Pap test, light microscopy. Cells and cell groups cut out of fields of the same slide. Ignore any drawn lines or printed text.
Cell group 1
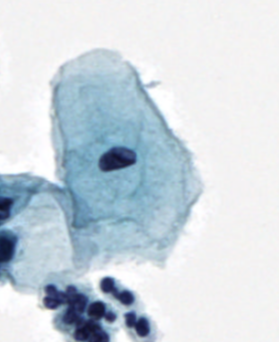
Seen here: intermediate squamous cell(s) (category: normal cellular component).
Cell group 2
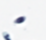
The finding here is endocervical glandular cell(s).
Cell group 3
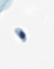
Interpretation: endocervical glandular cell(s).
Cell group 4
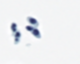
This shows endocervical glandular cell(s).
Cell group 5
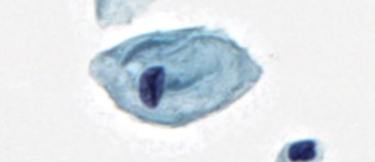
Interpretation: intermediate squamous cell(s).
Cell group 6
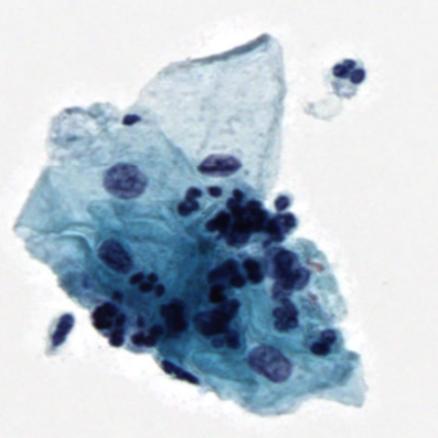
Intermediate squamous cell(s). Category: normal cellular component.
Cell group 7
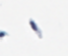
Endocervical glandular cell(s). Category: normal cellular component.
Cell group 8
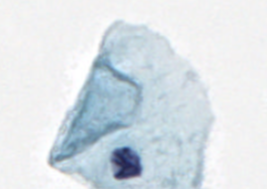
Read as superficial squamous cell(s).